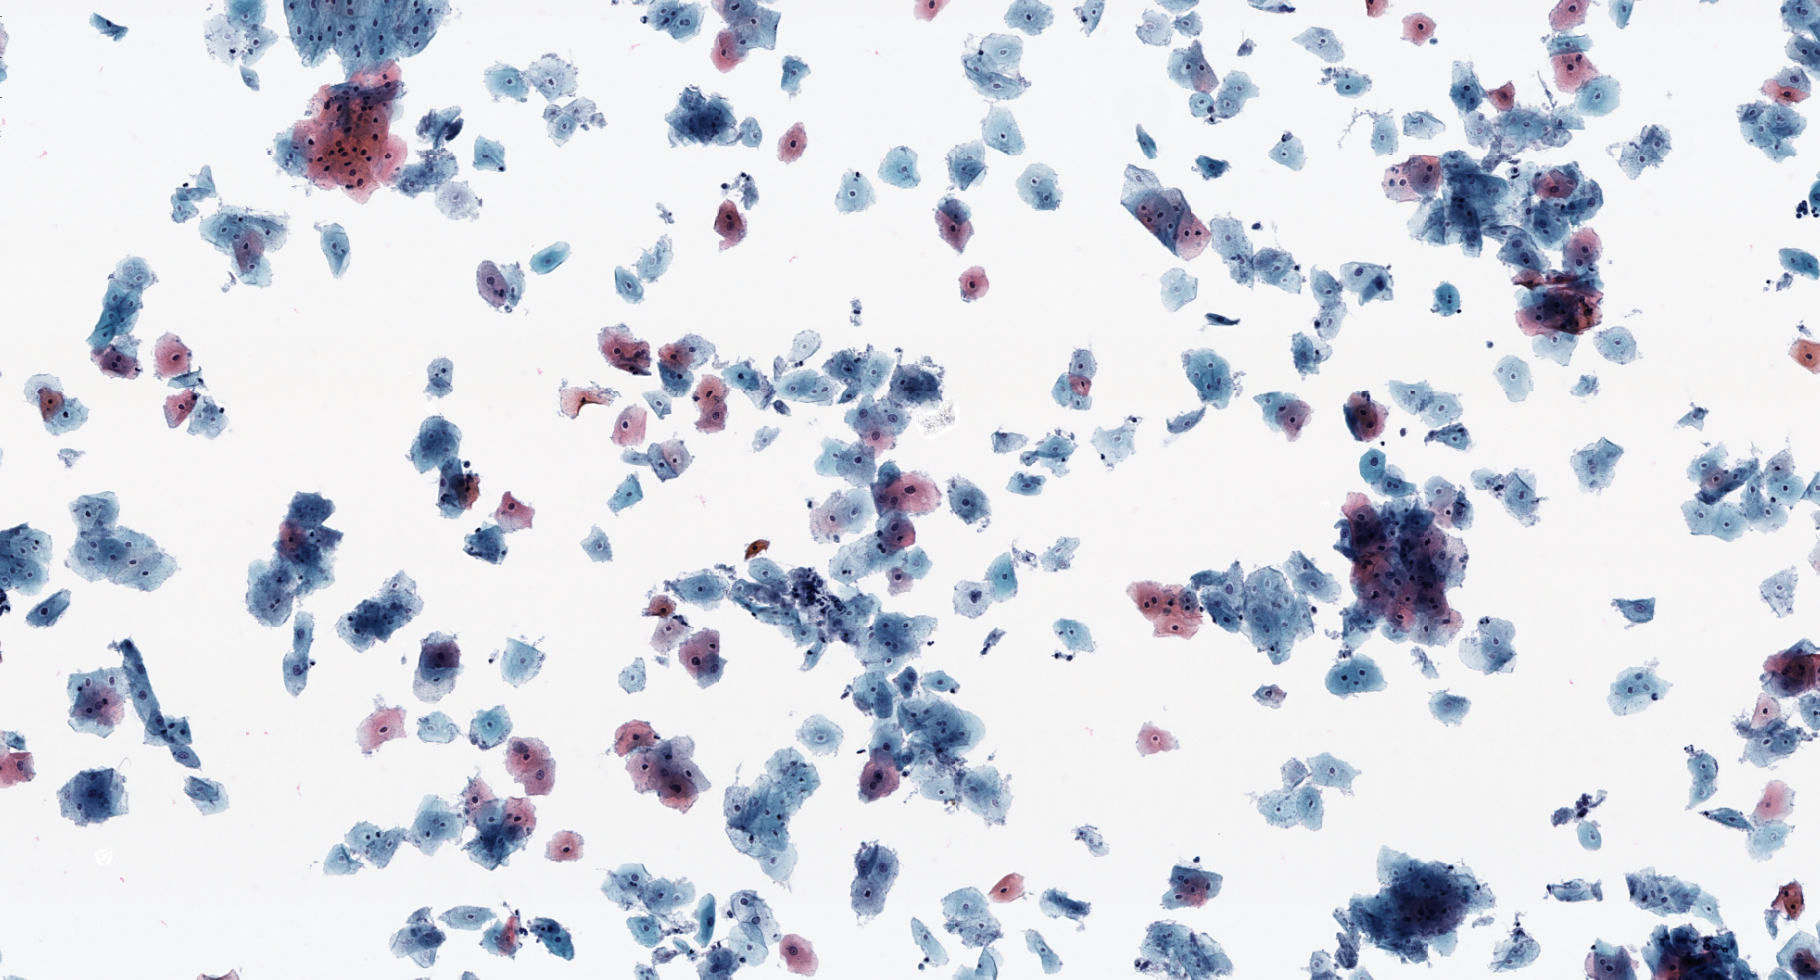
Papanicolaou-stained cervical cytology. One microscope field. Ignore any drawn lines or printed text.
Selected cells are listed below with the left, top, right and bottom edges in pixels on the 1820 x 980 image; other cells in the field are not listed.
- left=586, top=388, right=666, bottom=459: squamous cell(s) with a perinuclear halo
- left=868, top=651, right=952, bottom=712: parabasal cell(s)
- left=973, top=146, right=1088, bottom=240: squamous cell(s) with a perinuclear halo
- left=1093, top=693, right=1222, bottom=786: squamous cell(s) with a perinuclear halo